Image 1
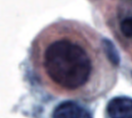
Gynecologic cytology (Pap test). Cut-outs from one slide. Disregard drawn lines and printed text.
The finding here is atypical squamous cells, cannot exclude HSIL (ASC-H).
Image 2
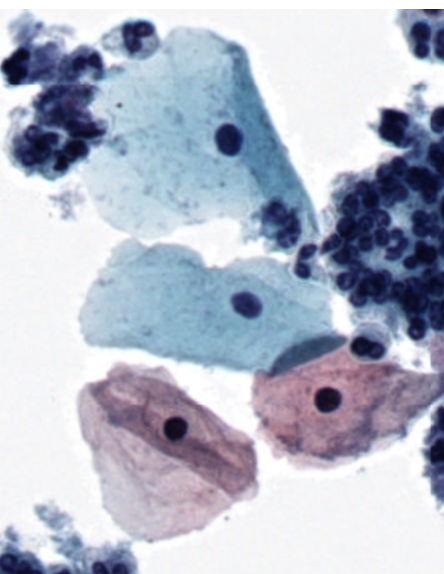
Superficial squamous cell(s). Category: normal cellular component.
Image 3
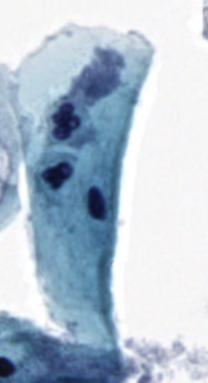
The finding here is superficial squamous cell(s).
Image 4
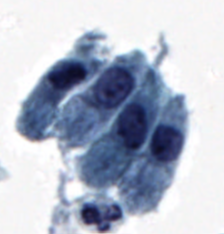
The finding here is endocervical glandular cell(s).
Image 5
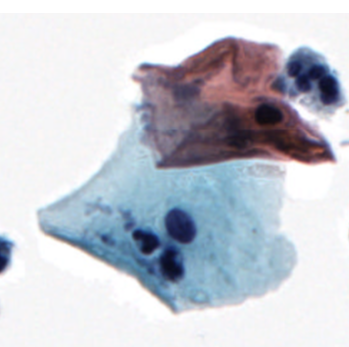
Superficial squamous cell(s).
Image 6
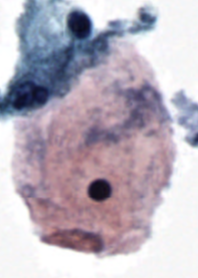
The finding here is superficial squamous cell(s).